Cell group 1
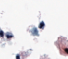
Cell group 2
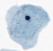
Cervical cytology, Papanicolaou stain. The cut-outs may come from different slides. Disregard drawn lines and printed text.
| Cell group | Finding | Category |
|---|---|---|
| 1 | Trichomonas vaginalis | organism |
| 2 | superficial squamous cell(s) | normal cellular component |